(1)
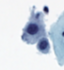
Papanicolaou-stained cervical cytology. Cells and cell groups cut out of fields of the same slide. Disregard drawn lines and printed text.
Interpretation: squamous metaplasia.
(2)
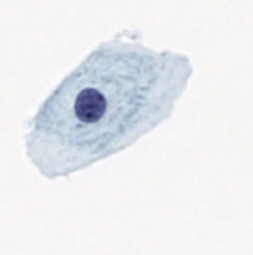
Intermediate squamous cell(s).